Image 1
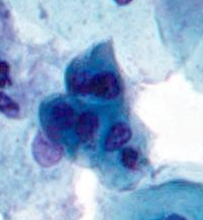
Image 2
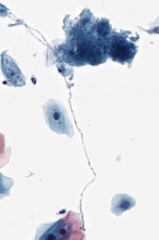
Cervical Pap test under the microscope.
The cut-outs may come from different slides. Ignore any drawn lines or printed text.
Image 1: low-grade squamous intraepithelial lesion (LSIL)
Image 2: fungal organisms morphologically consistent with Candida spp.